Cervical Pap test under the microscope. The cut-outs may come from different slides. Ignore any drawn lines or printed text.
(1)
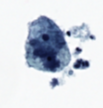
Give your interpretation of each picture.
Interpretation: Gardnerella vaginalis.
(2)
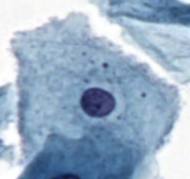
This shows intermediate squamous cell(s).
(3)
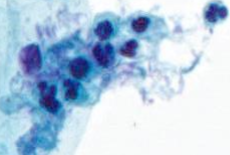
Interpretation: neutrophil(s).
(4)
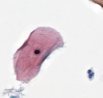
Superficial squamous cell(s).
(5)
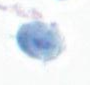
Trichomonas vaginalis. Category: organism.